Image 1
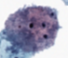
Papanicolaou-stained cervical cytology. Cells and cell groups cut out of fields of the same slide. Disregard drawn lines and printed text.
Gardnerella vaginalis.
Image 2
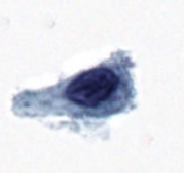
The finding here is HSIL.
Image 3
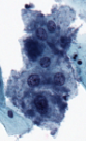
Interpretation: parabasal cell(s).
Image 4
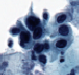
HSIL. Category: epithelial cell abnormality, squamous.
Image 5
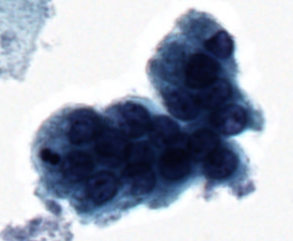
Interpretation: endocervical glandular cell(s).